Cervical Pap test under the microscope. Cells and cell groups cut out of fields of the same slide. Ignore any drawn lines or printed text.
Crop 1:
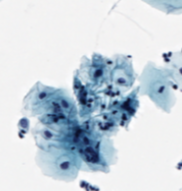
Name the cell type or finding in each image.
Fungal organisms morphologically consistent with Candida spp. Category: organism.
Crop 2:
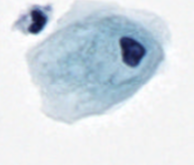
The finding here is superficial squamous cell(s).
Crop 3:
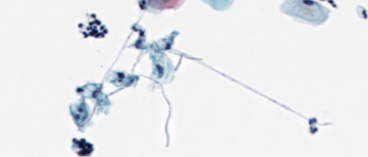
Fungal organisms morphologically consistent with Candida spp. Category: organism.
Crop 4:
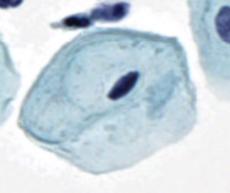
This shows superficial squamous cell(s).
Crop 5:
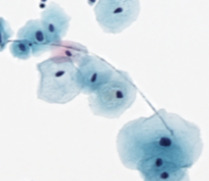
The finding here is fungal organisms morphologically consistent with Candida spp.
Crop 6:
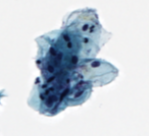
The finding here is fungal organisms morphologically consistent with Candida spp.